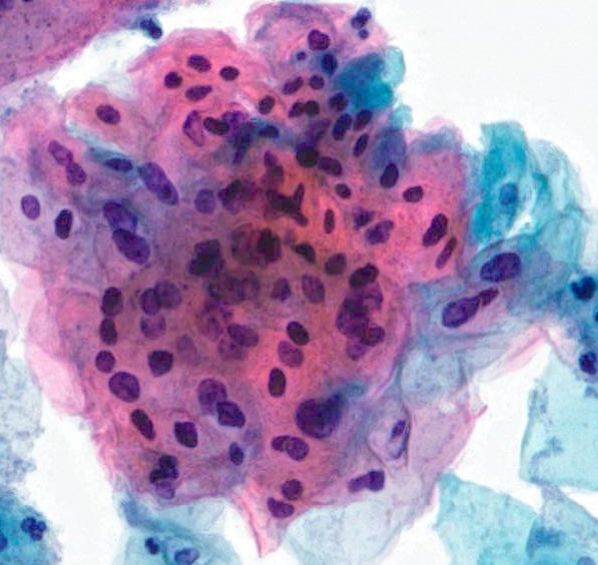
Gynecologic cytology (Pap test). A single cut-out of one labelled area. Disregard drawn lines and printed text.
{"finding": "LSIL", "category": "epithelial cell abnormality, squamous"}